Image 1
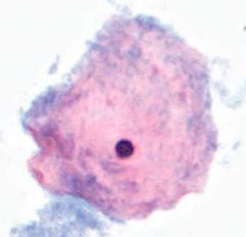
Gynecologic cytology (Pap test).
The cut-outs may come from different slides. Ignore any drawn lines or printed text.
This shows Gardnerella vaginalis.
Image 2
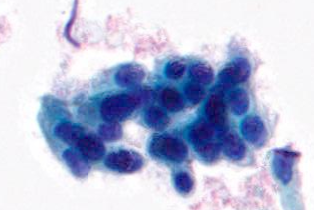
This shows high-grade squamous intraepithelial lesion (HSIL).
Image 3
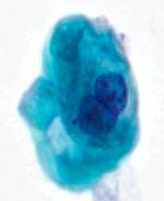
ASC-US.
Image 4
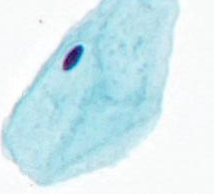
Read as superficial squamous cell(s).